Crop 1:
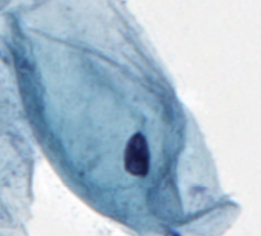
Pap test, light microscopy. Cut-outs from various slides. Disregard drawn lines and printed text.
Seen here: intermediate squamous cell(s) (category: normal cellular component).
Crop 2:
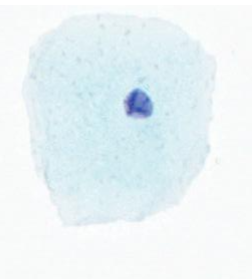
Seen here: intermediate squamous cell(s) (category: normal cellular component).
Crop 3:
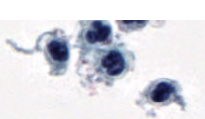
Read as polymorphonuclear neutrophil(s).
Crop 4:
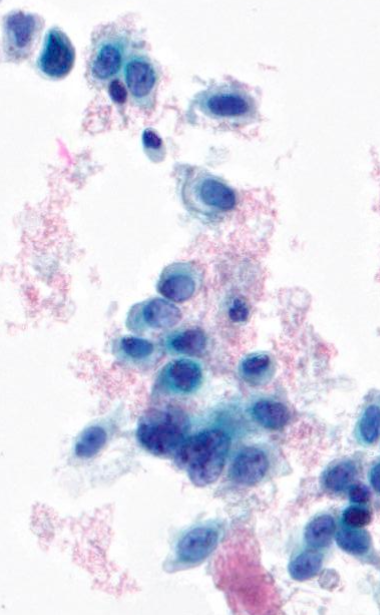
Read as HSIL.
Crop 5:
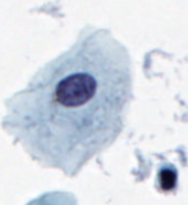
Interpretation: intermediate squamous cell(s).